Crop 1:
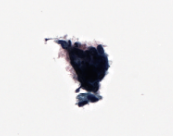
Pap test, light microscopy.
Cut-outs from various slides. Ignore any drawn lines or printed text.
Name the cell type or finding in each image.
This shows atypical glandular cells, not otherwise specified (AGC-NOS).
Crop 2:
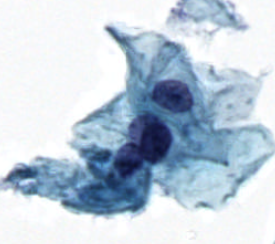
Intermediate squamous cell(s). Category: normal cellular component.
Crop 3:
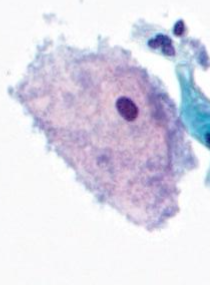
Interpretation: Gardnerella vaginalis (shift in flora suggestive of bacterial vaginosis).
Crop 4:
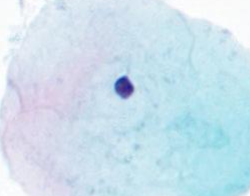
Superficial squamous cell(s).
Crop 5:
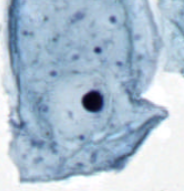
Interpretation: superficial squamous cell(s).
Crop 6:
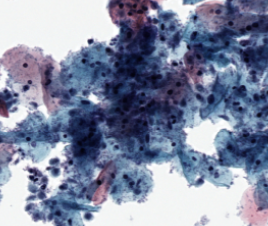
Interpretation: Gardnerella vaginalis (shift in flora suggestive of bacterial vaginosis).